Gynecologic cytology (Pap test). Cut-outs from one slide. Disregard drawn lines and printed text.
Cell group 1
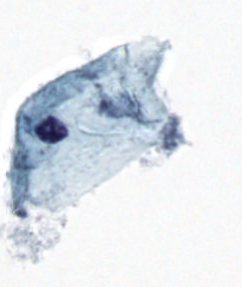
This shows superficial squamous cell(s).
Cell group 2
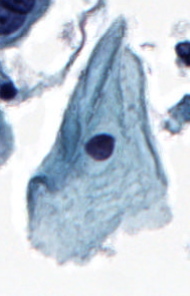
This shows superficial squamous cell(s).
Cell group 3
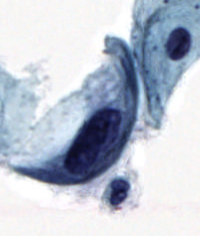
Interpretation: low-grade squamous intraepithelial lesion (LSIL).
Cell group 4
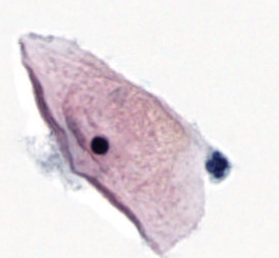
Interpretation: superficial squamous cell(s).